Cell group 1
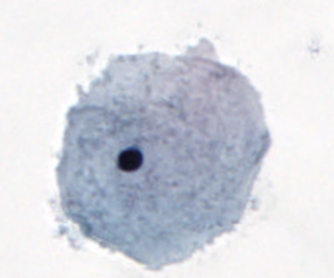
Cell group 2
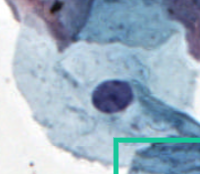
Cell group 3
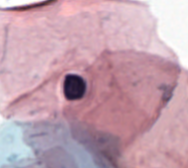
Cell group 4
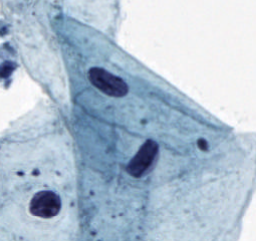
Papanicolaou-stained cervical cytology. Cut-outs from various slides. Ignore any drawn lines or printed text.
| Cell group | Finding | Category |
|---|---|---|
| 1 | superficial squamous cell(s) | normal cellular component |
| 2 | intermediate squamous cell(s) | normal cellular component |
| 3 | superficial squamous cell(s) | normal cellular component |
| 4 | superficial squamous cell(s) | normal cellular component |